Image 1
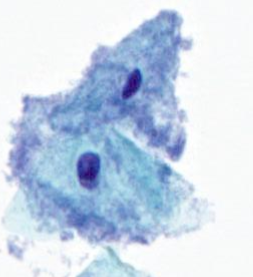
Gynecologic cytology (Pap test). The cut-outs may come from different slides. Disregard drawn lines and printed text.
Finding: Gardnerella vaginalis
Category: organism
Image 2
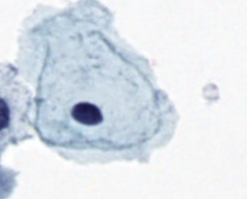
Finding: superficial squamous cell(s)
Category: normal cellular component
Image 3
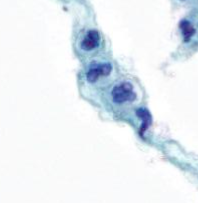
Finding: polymorphonuclear neutrophil(s)
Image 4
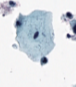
Finding: superficial squamous cell(s)
Category: normal cellular component
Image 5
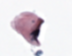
Finding: keratotic change
Category: non-neoplastic finding
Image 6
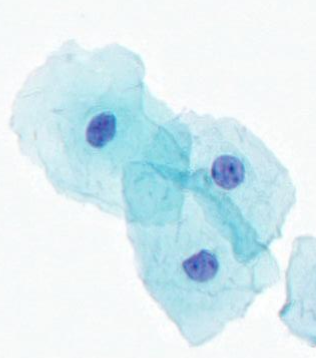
Finding: intermediate squamous cell(s)
Category: normal cellular component